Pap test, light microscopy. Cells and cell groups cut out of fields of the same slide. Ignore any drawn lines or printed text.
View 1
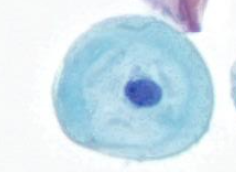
Parabasal cell(s). Category: normal cellular component.
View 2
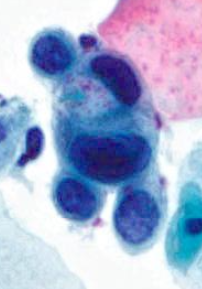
This shows HSIL.